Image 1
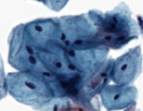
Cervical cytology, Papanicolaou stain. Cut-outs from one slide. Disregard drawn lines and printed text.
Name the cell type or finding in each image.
The finding here is intermediate squamous cell(s).
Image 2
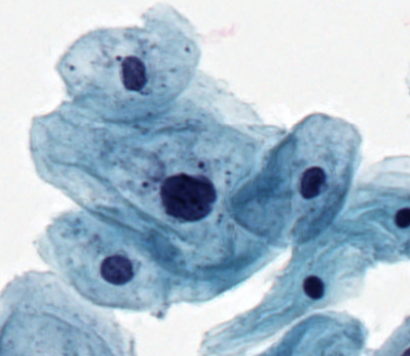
Interpretation: intermediate squamous cell(s).
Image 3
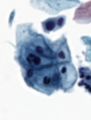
Read as intermediate squamous cell(s).
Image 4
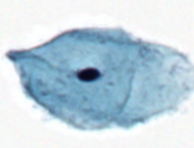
Intermediate squamous cell(s).
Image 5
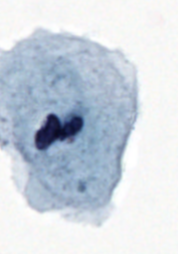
Read as superficial squamous cell(s).